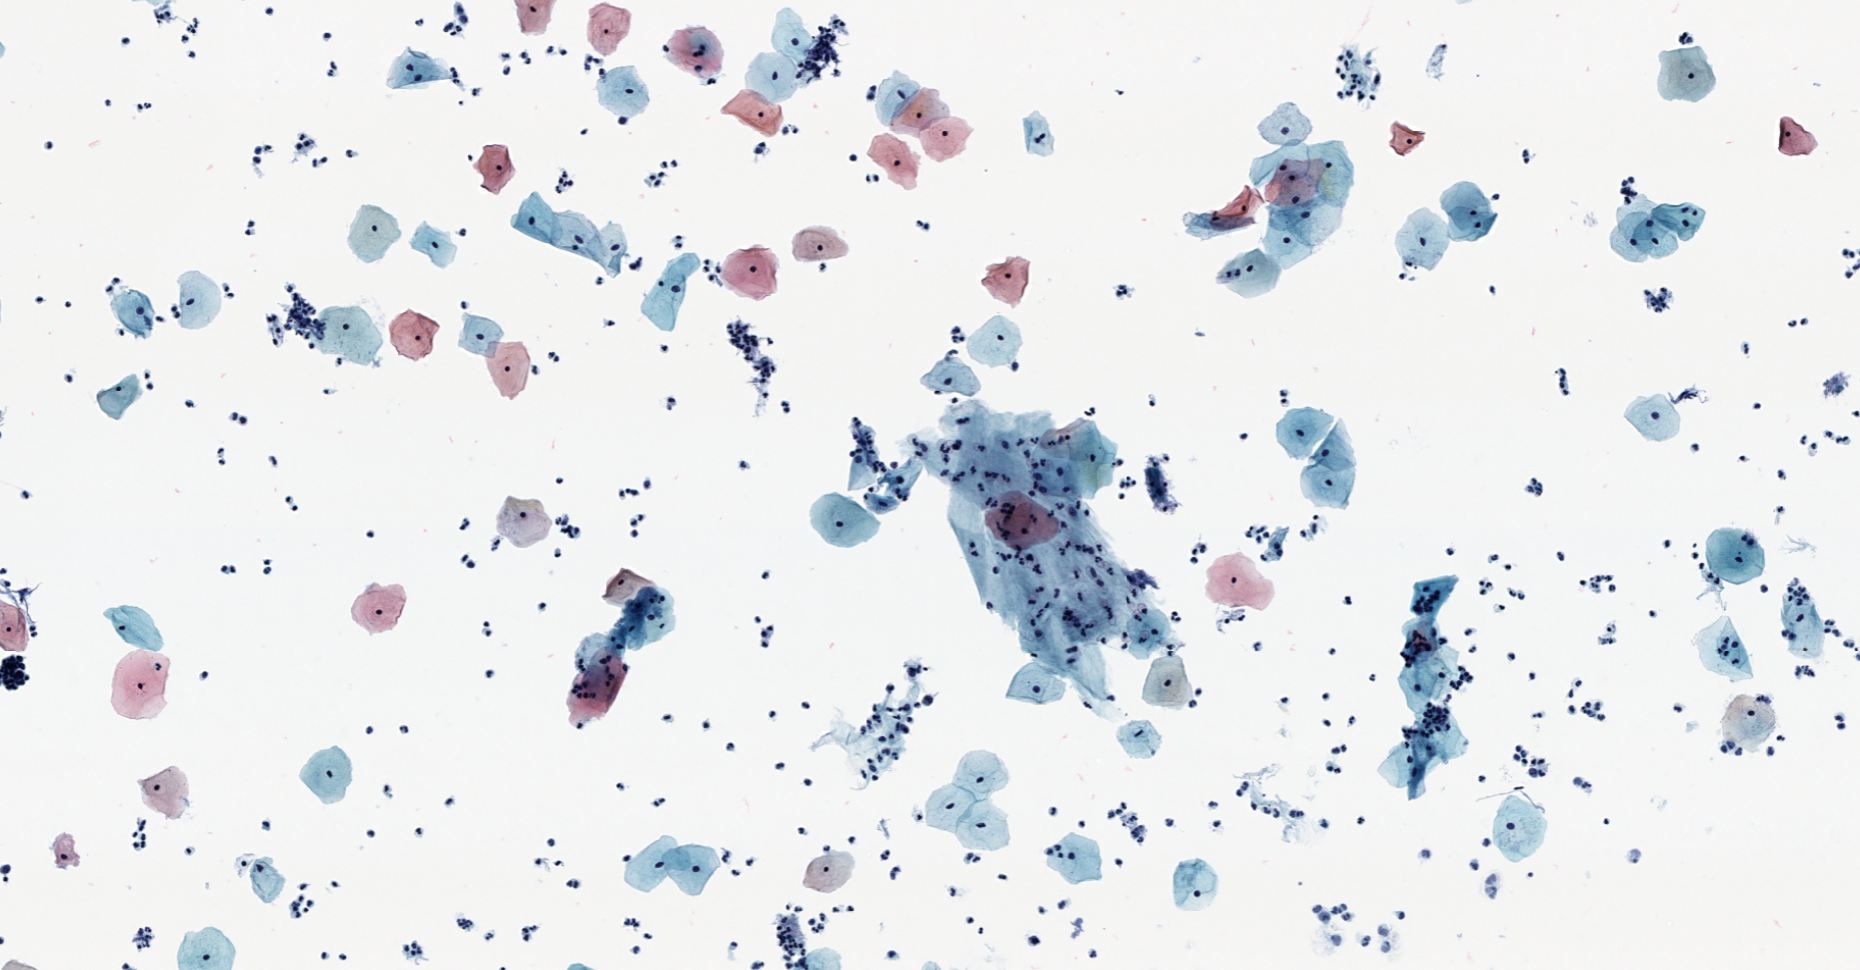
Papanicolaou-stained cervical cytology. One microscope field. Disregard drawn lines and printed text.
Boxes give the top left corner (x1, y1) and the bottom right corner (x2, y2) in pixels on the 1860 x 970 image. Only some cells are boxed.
- x1=974, y1=480, x2=1073, y2=553: superficial squamous cell(s)
- x1=1683, y1=516, x2=1791, y2=600: superficial squamous cell(s)